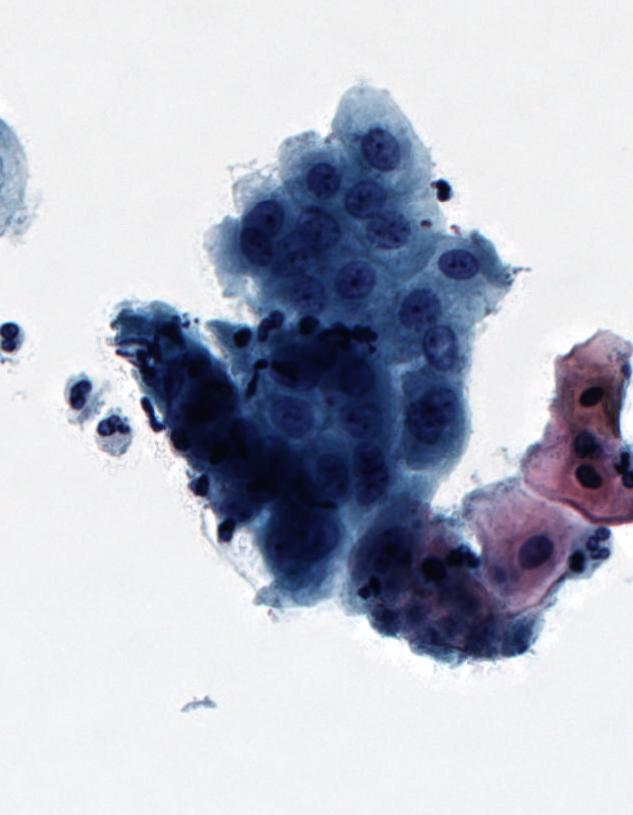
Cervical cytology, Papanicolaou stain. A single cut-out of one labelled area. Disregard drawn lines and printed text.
Interpretation: squamous metaplasia.